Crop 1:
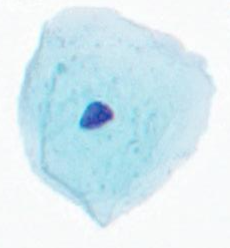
Gynecologic cytology (Pap test).
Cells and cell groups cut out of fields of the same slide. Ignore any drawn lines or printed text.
Seen here: intermediate squamous cell(s) (category: normal cellular component).
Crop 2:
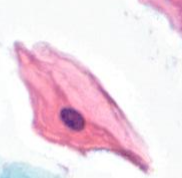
The finding here is superficial squamous cell(s).
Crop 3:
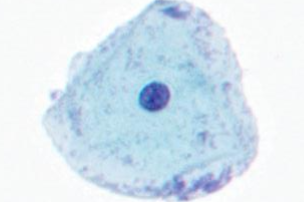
Seen here: intermediate squamous cell(s) (category: normal cellular component).
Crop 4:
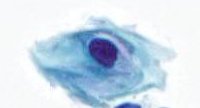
Read as atypical squamous cells of undetermined significance (ASC-US).
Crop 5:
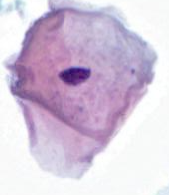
Interpretation: superficial squamous cell(s).
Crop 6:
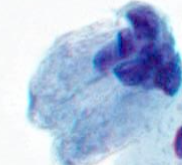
Endocervical glandular cell(s).
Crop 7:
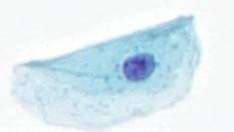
This shows intermediate squamous cell(s).
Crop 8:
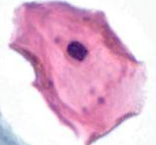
This shows superficial squamous cell(s).